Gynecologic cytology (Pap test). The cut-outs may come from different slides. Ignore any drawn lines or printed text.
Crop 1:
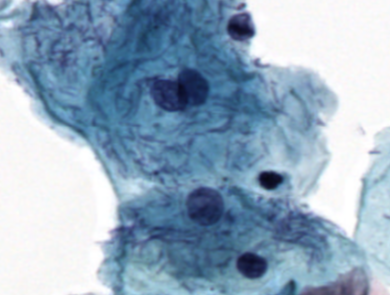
{"finding": "intermediate squamous cell(s)", "category": "normal cellular component"}
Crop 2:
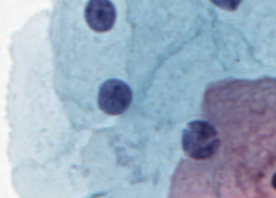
{"finding": "intermediate squamous cell(s)", "category": "normal cellular component"}